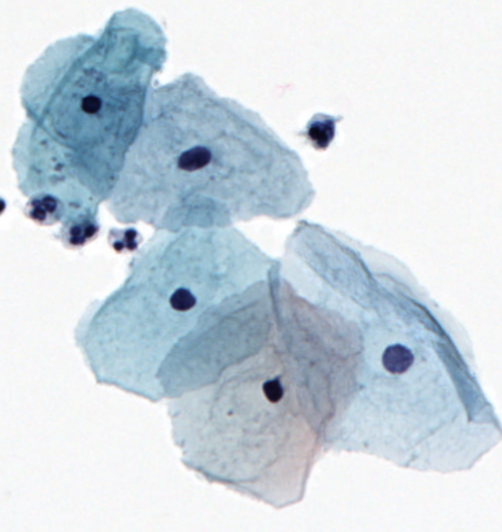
Papanicolaou-stained cervical cytology.
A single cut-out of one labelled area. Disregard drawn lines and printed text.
Superficial squamous cell(s).